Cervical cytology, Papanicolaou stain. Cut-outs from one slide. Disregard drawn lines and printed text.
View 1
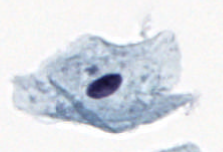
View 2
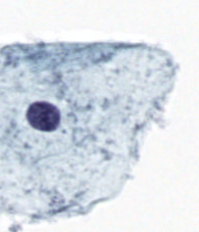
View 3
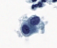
View 1: superficial squamous cell(s)
View 2: intermediate squamous cell(s)
View 3: atypical squamous cells, cannot exclude HSIL (ASC-H)